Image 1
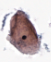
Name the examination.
Cervical Pap test under the microscope.
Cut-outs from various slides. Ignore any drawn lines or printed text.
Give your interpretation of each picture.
Interpretation: superficial squamous cell(s).
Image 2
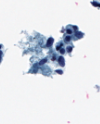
Endocervical cell(s). Category: normal cellular component.